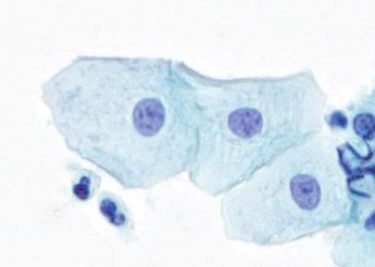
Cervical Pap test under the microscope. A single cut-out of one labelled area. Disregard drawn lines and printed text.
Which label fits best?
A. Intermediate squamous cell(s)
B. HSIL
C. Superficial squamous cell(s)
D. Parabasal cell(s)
A. Intermediate squamous cell(s)